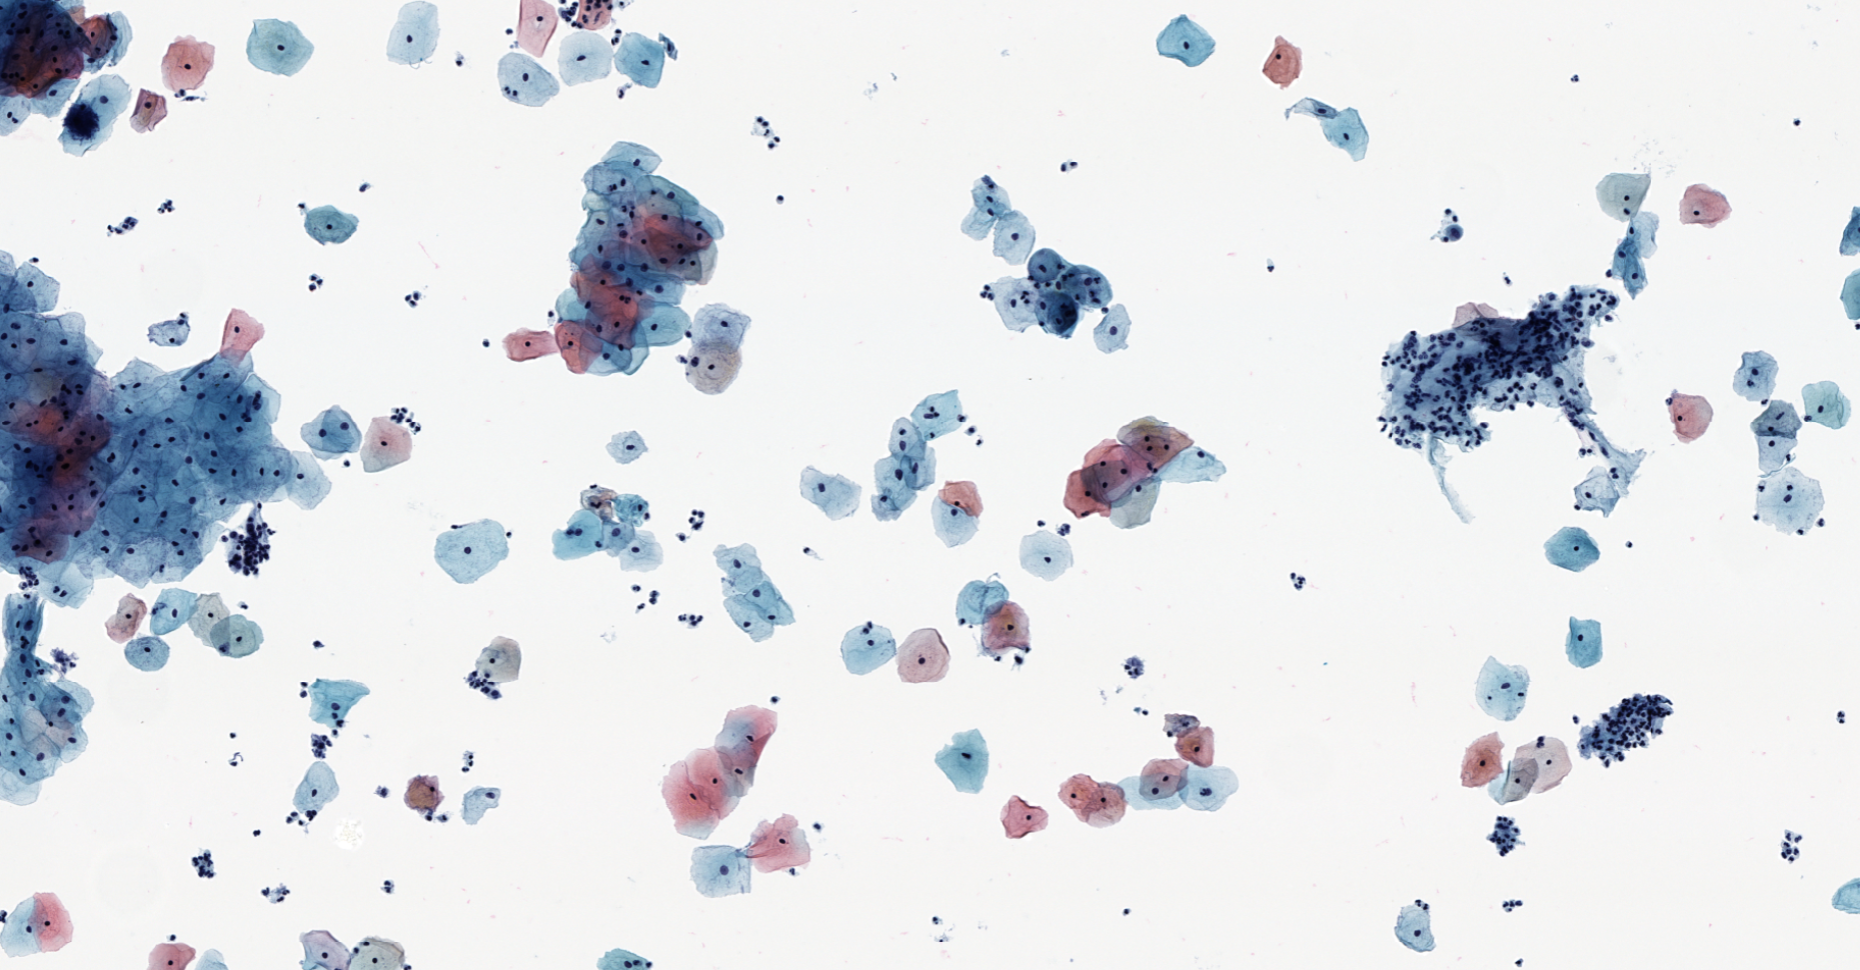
Papanicolaou-stained cervical cytology.
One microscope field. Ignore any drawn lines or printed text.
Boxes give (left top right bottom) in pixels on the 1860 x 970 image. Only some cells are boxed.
1. Intermediate squamous cell(s): (841 401 981 523)